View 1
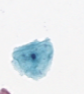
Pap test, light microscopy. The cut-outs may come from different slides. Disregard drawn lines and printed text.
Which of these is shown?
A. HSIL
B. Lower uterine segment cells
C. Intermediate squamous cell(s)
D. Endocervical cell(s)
C. Intermediate squamous cell(s)
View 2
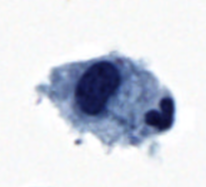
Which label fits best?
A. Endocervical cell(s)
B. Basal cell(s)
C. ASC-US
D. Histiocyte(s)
C. ASC-US